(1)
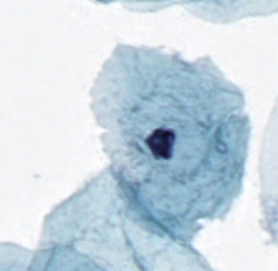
Cervical cytology, Papanicolaou stain.
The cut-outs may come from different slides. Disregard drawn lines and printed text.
Interpretation: intermediate squamous cell(s).
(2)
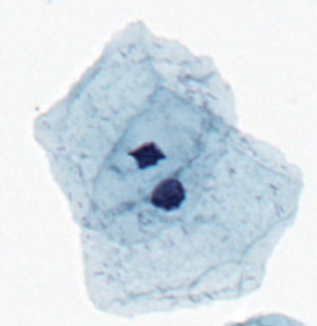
Seen here: intermediate squamous cell(s) (category: normal cellular component).
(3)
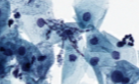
Read as fungal organisms morphologically consistent with Candida spp.
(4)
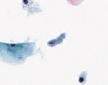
Trichomonas vaginalis. Category: organism.
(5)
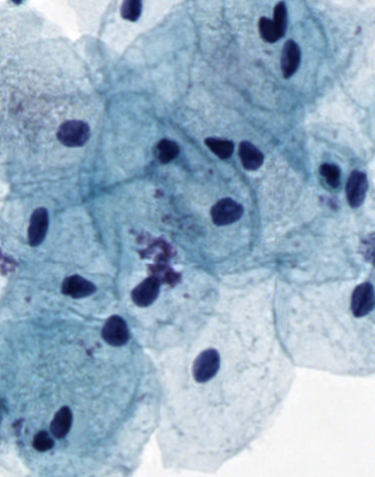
Interpretation: intermediate squamous cell(s).
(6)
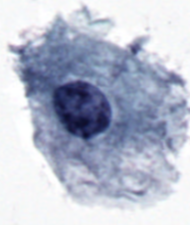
Interpretation: low-grade squamous intraepithelial lesion (LSIL).